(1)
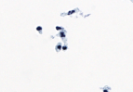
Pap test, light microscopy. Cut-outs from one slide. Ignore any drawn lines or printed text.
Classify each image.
Polymorphonuclear neutrophil(s).
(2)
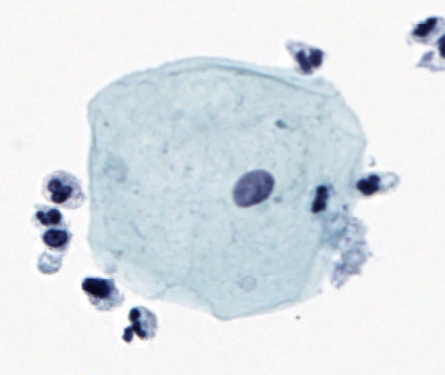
Intermediate squamous cell(s).
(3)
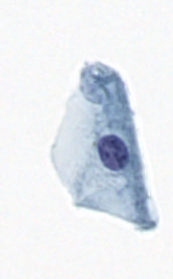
Intermediate squamous cell(s).
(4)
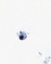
Interpretation: polymorphonuclear neutrophil(s).